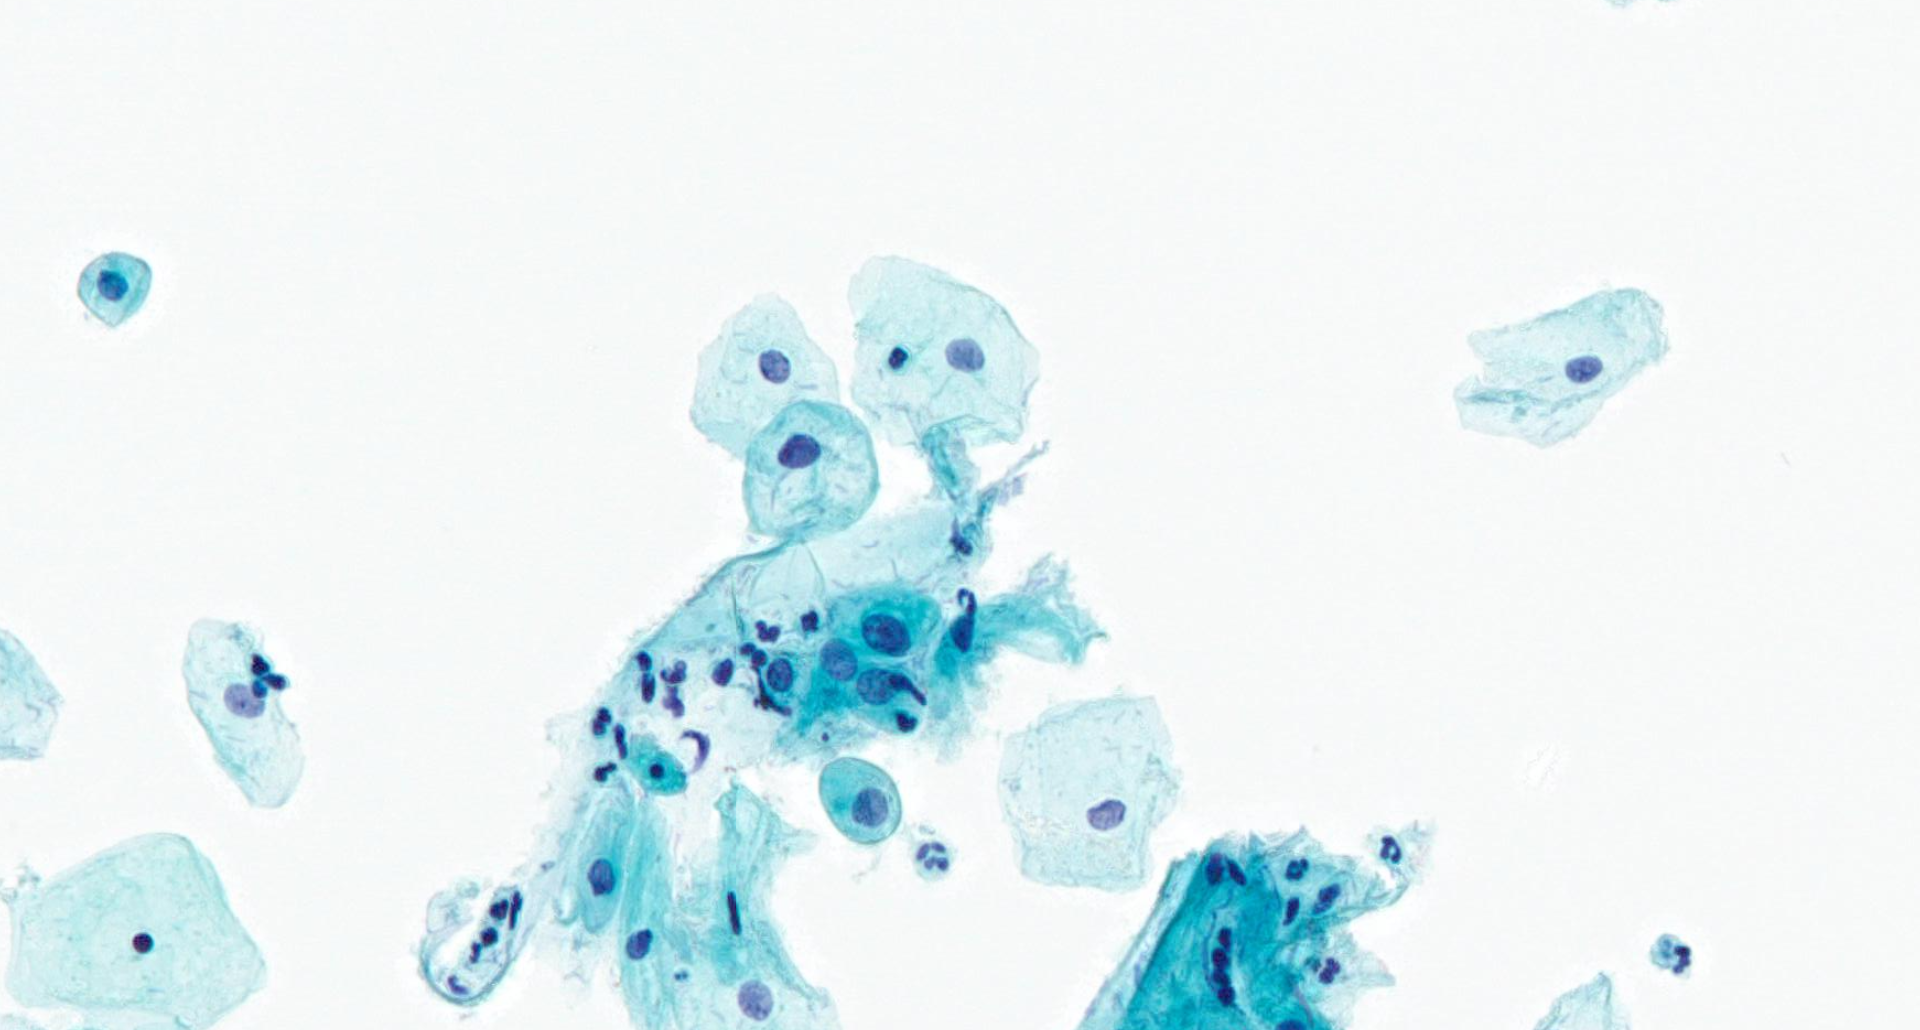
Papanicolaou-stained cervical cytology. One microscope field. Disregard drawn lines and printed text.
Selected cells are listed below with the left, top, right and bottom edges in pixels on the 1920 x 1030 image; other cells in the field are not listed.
1. Superficial squamous cell(s): left=0, top=798, right=294, bottom=1023
2. Squamous metaplasia: left=34, top=223, right=198, bottom=378
3. Squamous metaplasia: left=699, top=559, right=995, bottom=767
4. ASC-US: left=724, top=376, right=876, bottom=548
5. Squamous metaplasia: left=774, top=728, right=938, bottom=872
6. Superficial squamous cell(s): left=951, top=666, right=1230, bottom=926